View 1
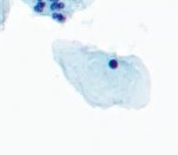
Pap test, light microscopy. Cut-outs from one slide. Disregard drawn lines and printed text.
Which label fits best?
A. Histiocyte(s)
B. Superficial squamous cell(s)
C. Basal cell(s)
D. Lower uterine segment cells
B. Superficial squamous cell(s)
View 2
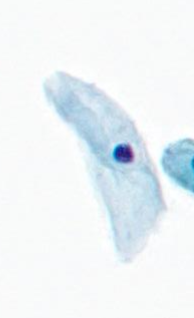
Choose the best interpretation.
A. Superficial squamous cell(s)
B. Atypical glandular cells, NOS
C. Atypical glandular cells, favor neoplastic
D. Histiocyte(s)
A. Superficial squamous cell(s)
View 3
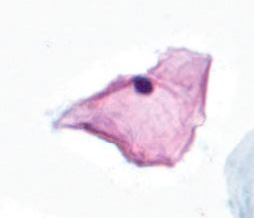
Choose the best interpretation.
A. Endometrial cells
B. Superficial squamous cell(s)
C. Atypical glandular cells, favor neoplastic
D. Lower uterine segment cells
B. Superficial squamous cell(s)